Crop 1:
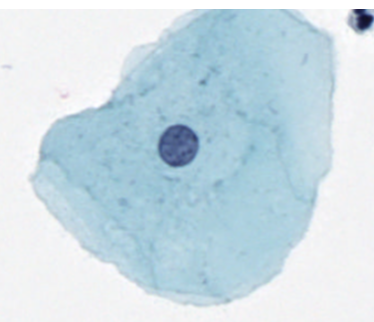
Gynecologic cytology (Pap test).
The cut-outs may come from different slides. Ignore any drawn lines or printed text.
Interpretation: intermediate squamous cell(s).
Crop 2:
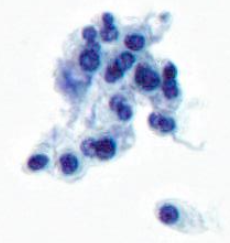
Read as neutrophil(s).
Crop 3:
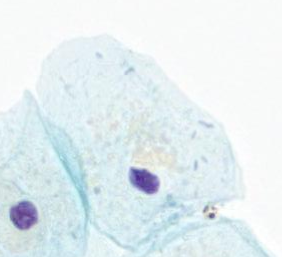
This shows superficial squamous cell(s).
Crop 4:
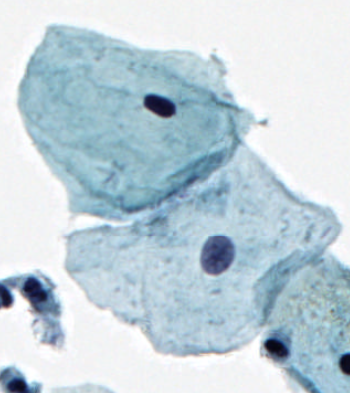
This shows intermediate squamous cell(s).